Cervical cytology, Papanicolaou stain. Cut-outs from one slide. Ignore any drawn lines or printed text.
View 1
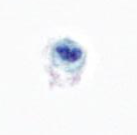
{"finding": "neutrophil(s)"}
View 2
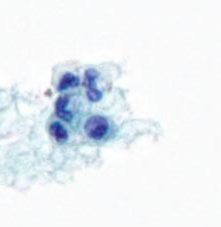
{"finding": "neutrophil(s)"}
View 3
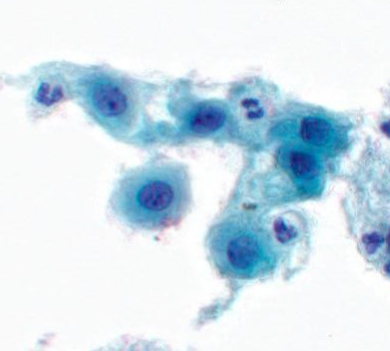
{"finding": "squamous metaplasia", "category": "non-neoplastic finding"}
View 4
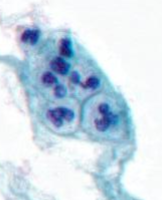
{"finding": "neutrophil(s)"}
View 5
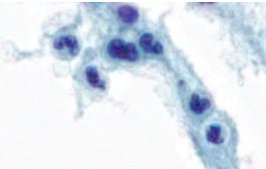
{"finding": "neutrophil(s)"}
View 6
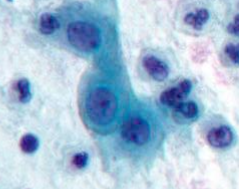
{"finding": "squamous metaplasia", "category": "non-neoplastic finding"}